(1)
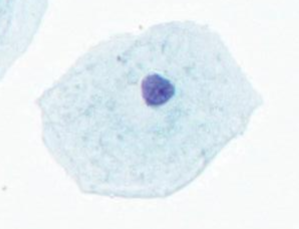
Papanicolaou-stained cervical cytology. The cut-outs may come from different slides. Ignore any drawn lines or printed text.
Interpretation: intermediate squamous cell(s).
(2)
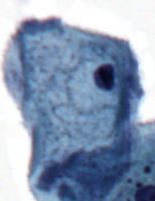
Seen here: intermediate squamous cell(s) (category: normal cellular component).
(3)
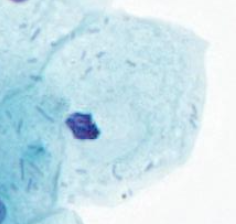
Superficial squamous cell(s). Category: normal cellular component.